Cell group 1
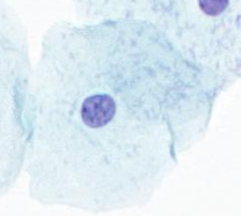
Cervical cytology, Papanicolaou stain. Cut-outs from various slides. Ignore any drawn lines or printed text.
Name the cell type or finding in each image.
Read as LSIL.
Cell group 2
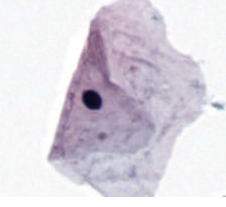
This shows superficial squamous cell(s).
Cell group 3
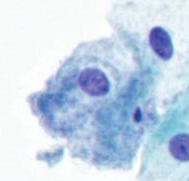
Gardnerella vaginalis.
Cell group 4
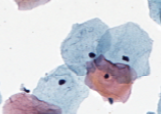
The finding here is superficial squamous cell(s).
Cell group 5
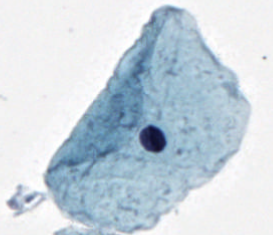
Read as superficial squamous cell(s).